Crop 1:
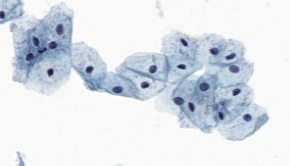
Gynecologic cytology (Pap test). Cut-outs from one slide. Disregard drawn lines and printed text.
Interpretation: intermediate squamous cell(s).
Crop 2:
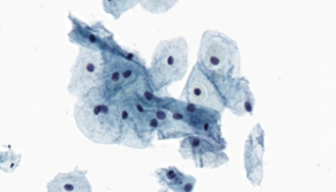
Intermediate squamous cell(s).
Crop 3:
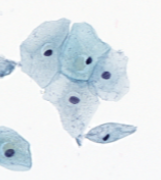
Interpretation: intermediate squamous cell(s).
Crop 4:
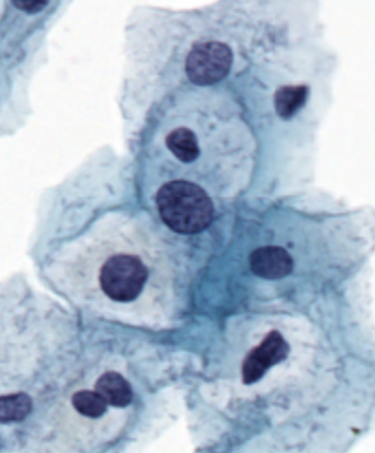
This shows low-grade squamous intraepithelial lesion (LSIL).
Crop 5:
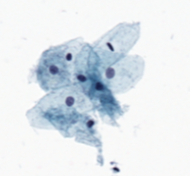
Read as intermediate squamous cell(s).